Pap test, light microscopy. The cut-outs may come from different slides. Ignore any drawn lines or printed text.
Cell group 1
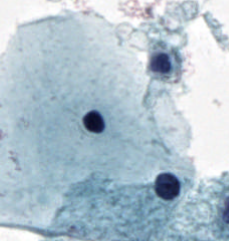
Finding: superficial squamous cell(s)
Category: normal cellular component
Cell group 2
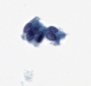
Finding: endocervical cell(s)
Category: normal cellular component
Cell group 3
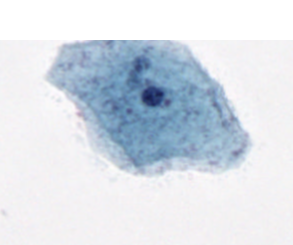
Finding: superficial squamous cell(s)
Category: normal cellular component
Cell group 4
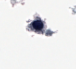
Finding: HSIL
Category: epithelial cell abnormality, squamous